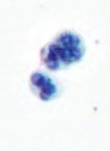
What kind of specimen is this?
Pap test, light microscopy.
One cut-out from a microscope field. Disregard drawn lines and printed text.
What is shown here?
Interpretation: polymorphonuclear neutrophil(s).